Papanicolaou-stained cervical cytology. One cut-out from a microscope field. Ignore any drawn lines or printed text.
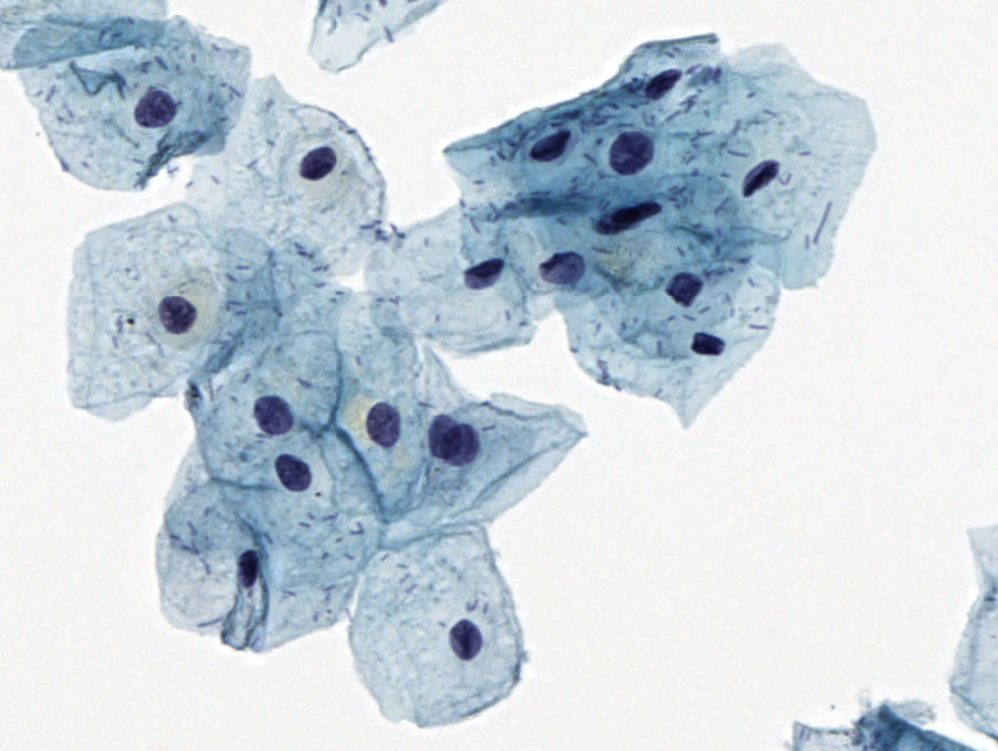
Read as intermediate squamous cell(s).